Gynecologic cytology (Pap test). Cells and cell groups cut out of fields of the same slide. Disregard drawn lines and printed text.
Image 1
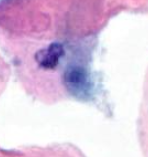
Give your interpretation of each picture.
The finding here is Trichomonas vaginalis.
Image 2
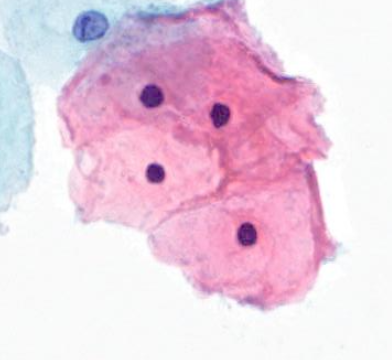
The finding here is superficial squamous cell(s).
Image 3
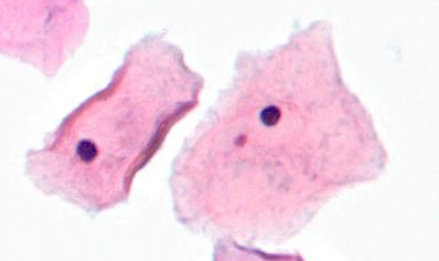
The finding here is superficial squamous cell(s).
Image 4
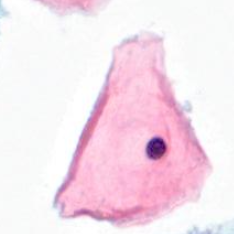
This shows superficial squamous cell(s).